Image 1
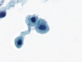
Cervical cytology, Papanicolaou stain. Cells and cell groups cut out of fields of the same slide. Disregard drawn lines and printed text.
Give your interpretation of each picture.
Parabasal cell(s).
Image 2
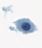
Read as parabasal cell(s).
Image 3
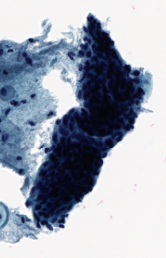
The finding here is parabasal cell(s).
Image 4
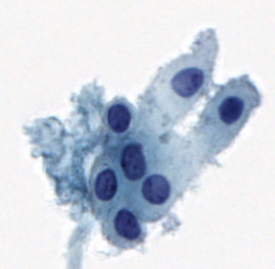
Parabasal cell(s). Category: normal cellular component.
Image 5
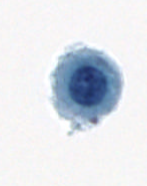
This shows parabasal cell(s).
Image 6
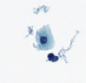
Seen here: parabasal cell(s) (category: normal cellular component).
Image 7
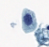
Read as parabasal cell(s).
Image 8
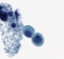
Seen here: basal cell(s) (category: normal cellular component).